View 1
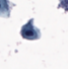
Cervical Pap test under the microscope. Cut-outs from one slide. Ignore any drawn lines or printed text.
This shows squamous metaplasia.
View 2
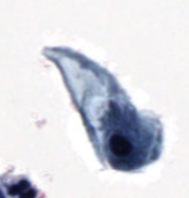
The finding here is superficial squamous cell(s).
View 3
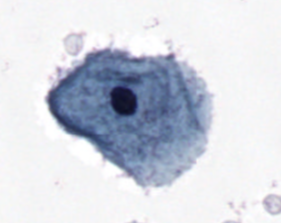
The finding here is superficial squamous cell(s).
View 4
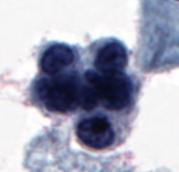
Endometrial cells.
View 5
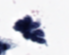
Seen here: HSV-infected cell(s) (category: organism).
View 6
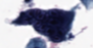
This shows HSV-infected cell(s).
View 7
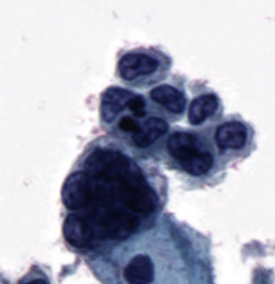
Interpretation: HSV-infected cell(s).
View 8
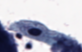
The finding here is squamous metaplasia.